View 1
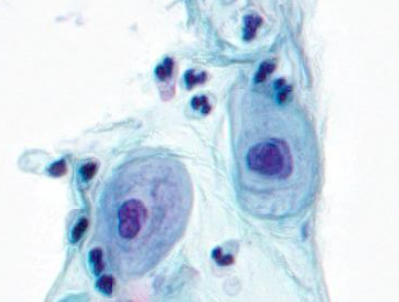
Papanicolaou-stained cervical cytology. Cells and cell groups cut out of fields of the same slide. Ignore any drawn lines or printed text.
Finding: atypical squamous cells of undetermined significance (ASC-US)
Category: epithelial cell abnormality, squamous
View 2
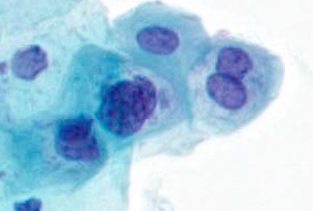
Finding: atypical squamous cells of undetermined significance (ASC-US)
Category: epithelial cell abnormality, squamous
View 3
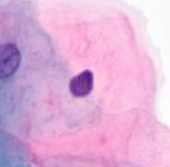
Finding: superficial squamous cell(s)
Category: normal cellular component
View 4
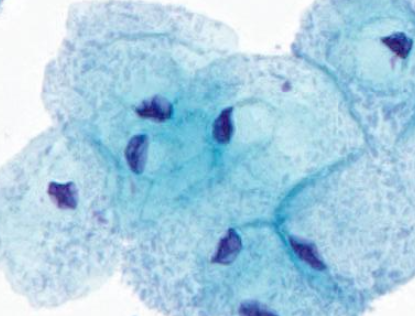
Finding: Gardnerella vaginalis
Category: organism
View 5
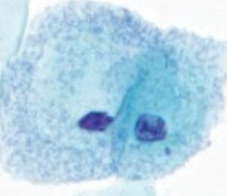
Finding: Gardnerella vaginalis
Category: organism
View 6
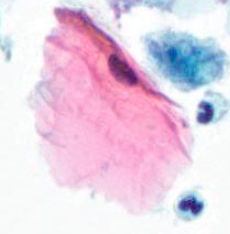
Finding: superficial squamous cell(s)
Category: normal cellular component
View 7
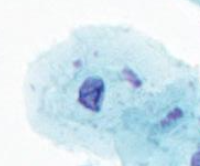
Finding: superficial squamous cell(s)
Category: normal cellular component
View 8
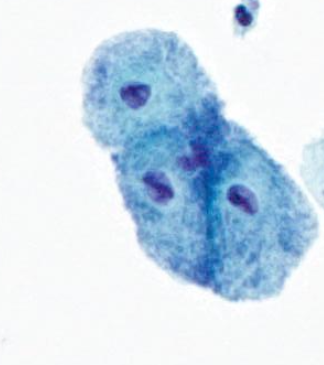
Finding: Gardnerella vaginalis
Category: organism